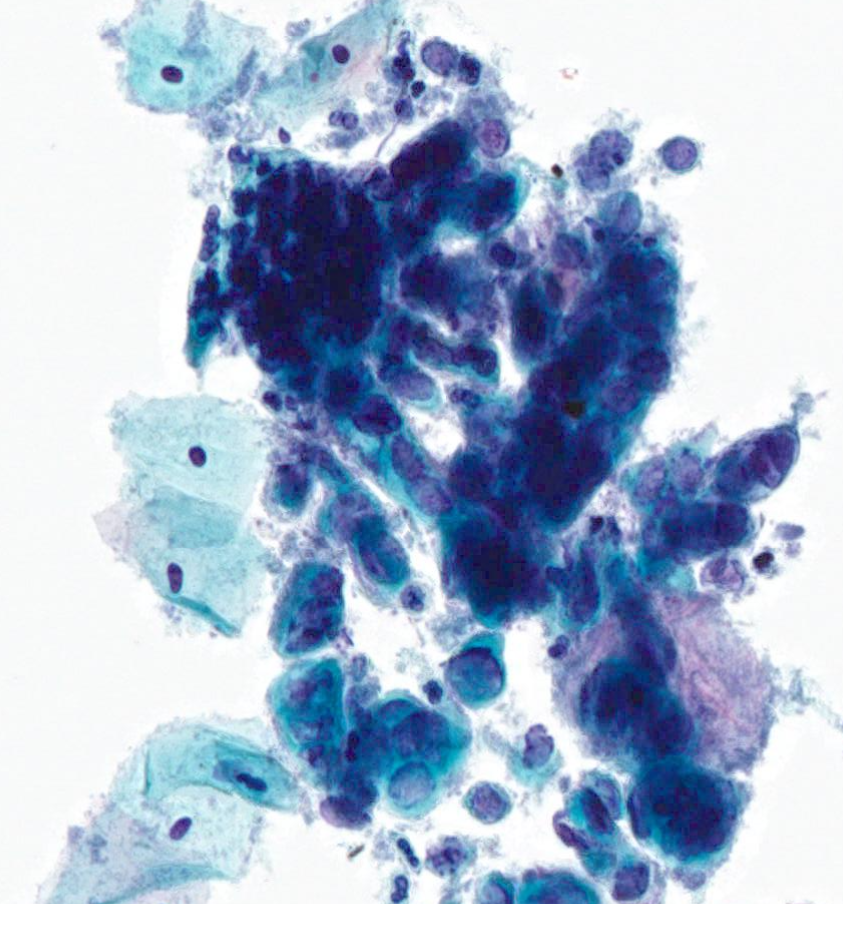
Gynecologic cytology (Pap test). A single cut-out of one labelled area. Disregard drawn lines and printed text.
Finding: squamous cell(s) with repair
Category: non-neoplastic finding